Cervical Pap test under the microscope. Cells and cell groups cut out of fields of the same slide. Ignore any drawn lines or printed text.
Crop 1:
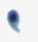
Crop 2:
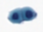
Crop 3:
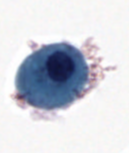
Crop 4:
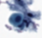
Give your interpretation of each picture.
Crop 1: squamous metaplasia
Crop 2: squamous metaplasia
Crop 3: squamous metaplasia
Crop 4: squamous metaplasia